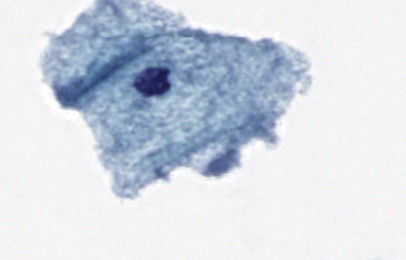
Cervical Pap test under the microscope.
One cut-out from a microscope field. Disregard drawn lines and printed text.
Finding: Gardnerella vaginalis
Category: organism